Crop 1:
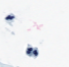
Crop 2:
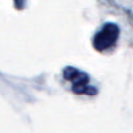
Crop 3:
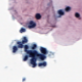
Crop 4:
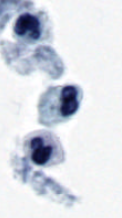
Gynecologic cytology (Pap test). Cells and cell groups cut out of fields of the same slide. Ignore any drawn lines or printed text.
{"crop_1": "neutrophil(s)", "crop_2": "neutrophil(s)", "crop_3": "neutrophil(s)", "crop_4": "neutrophil(s)"}